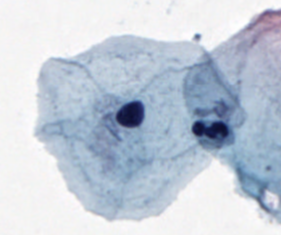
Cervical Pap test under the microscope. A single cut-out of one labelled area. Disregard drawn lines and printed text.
Finding: intermediate squamous cell(s)
Category: normal cellular component